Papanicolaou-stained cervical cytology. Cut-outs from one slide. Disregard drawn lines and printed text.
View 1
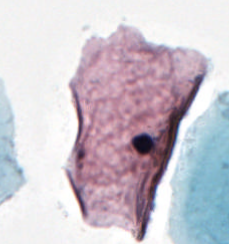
Superficial squamous cell(s). Category: normal cellular component.
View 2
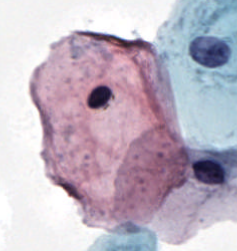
Superficial squamous cell(s).
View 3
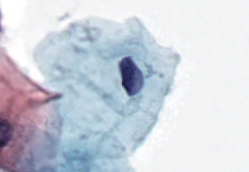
The finding here is intermediate squamous cell(s).
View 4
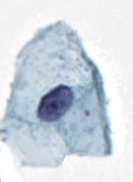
The finding here is intermediate squamous cell(s).
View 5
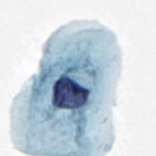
Read as intermediate squamous cell(s).
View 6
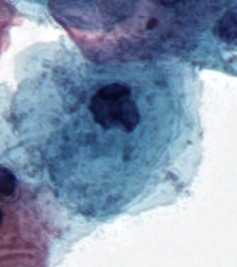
Read as intermediate squamous cell(s).
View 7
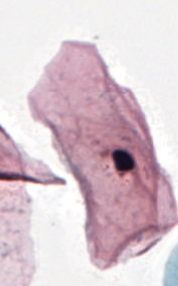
The finding here is superficial squamous cell(s).
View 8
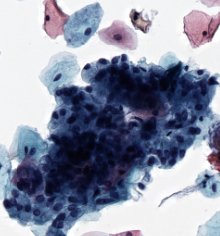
This shows endocervical cell(s).